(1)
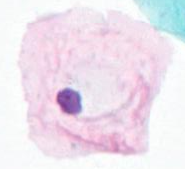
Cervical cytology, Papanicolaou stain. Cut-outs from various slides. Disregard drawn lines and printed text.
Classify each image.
This shows superficial squamous cell(s).
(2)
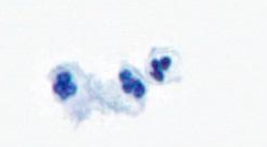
Read as neutrophil(s).
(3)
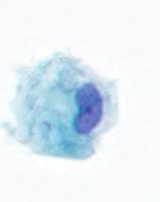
Read as histiocyte(s).
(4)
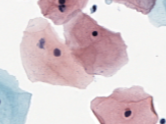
Superficial squamous cell(s).
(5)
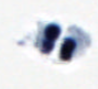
This shows neutrophil(s).
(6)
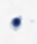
Interpretation: squamous metaplasia.
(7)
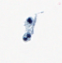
This shows neutrophil(s).
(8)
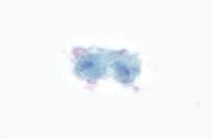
Trichomonas vaginalis. Category: organism.